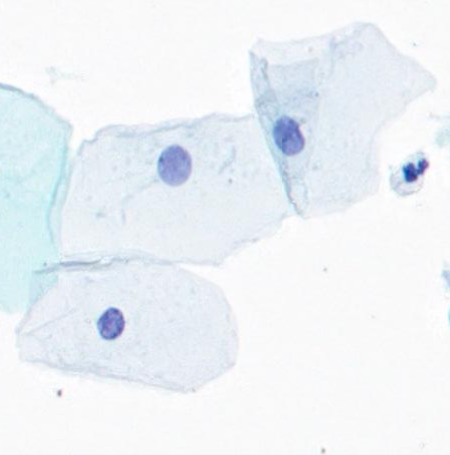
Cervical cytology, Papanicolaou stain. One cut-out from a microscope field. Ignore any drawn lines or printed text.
{"finding": "intermediate squamous cell(s)", "category": "normal cellular component"}